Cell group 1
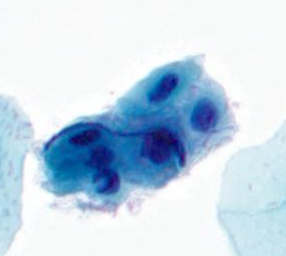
Cervical Pap test under the microscope.
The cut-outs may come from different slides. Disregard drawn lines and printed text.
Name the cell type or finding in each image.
This shows squamous metaplasia.
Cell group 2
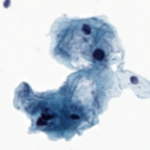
Seen here: intermediate squamous cell(s) (category: normal cellular component).
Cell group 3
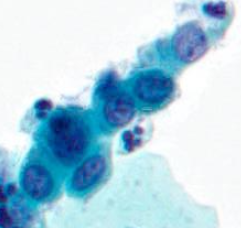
ASC-H.
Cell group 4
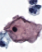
Superficial squamous cell(s). Category: normal cellular component.